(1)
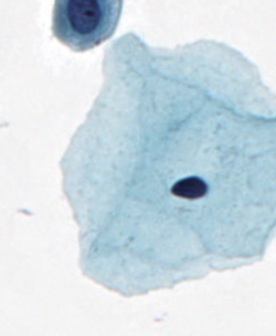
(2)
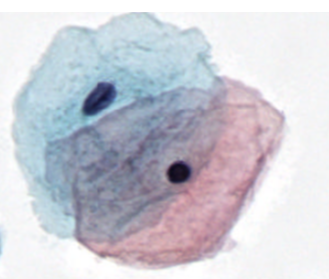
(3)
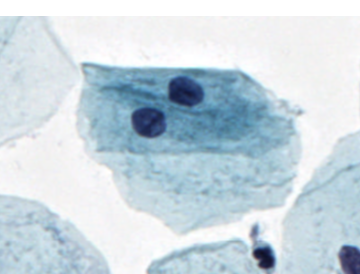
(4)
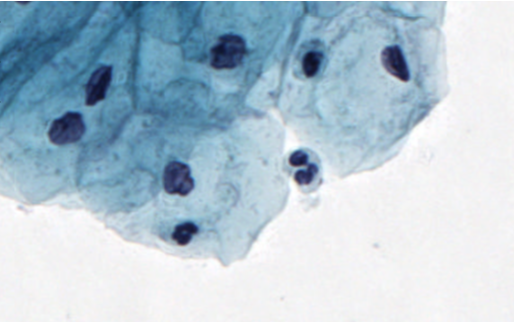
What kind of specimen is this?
Cervical Pap test under the microscope.
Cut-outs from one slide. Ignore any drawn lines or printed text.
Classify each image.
Image 1: superficial squamous cell(s)
Image 2: superficial squamous cell(s)
Image 3: intermediate squamous cell(s)
Image 4: intermediate squamous cell(s)